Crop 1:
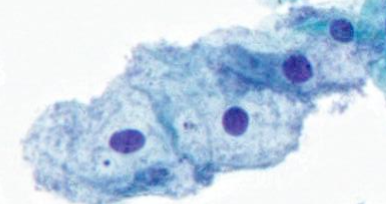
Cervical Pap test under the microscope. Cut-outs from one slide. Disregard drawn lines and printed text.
Finding: Gardnerella vaginalis (shift in flora suggestive of bacterial vaginosis)
Category: organism
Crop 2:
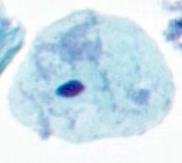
Finding: superficial squamous cell(s)
Category: normal cellular component
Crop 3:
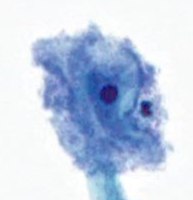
Finding: Gardnerella vaginalis (shift in flora suggestive of bacterial vaginosis)
Category: organism
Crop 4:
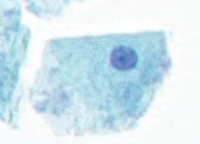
Finding: intermediate squamous cell(s)
Category: normal cellular component
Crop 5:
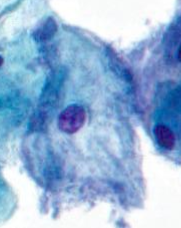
Finding: Gardnerella vaginalis (shift in flora suggestive of bacterial vaginosis)
Category: organism